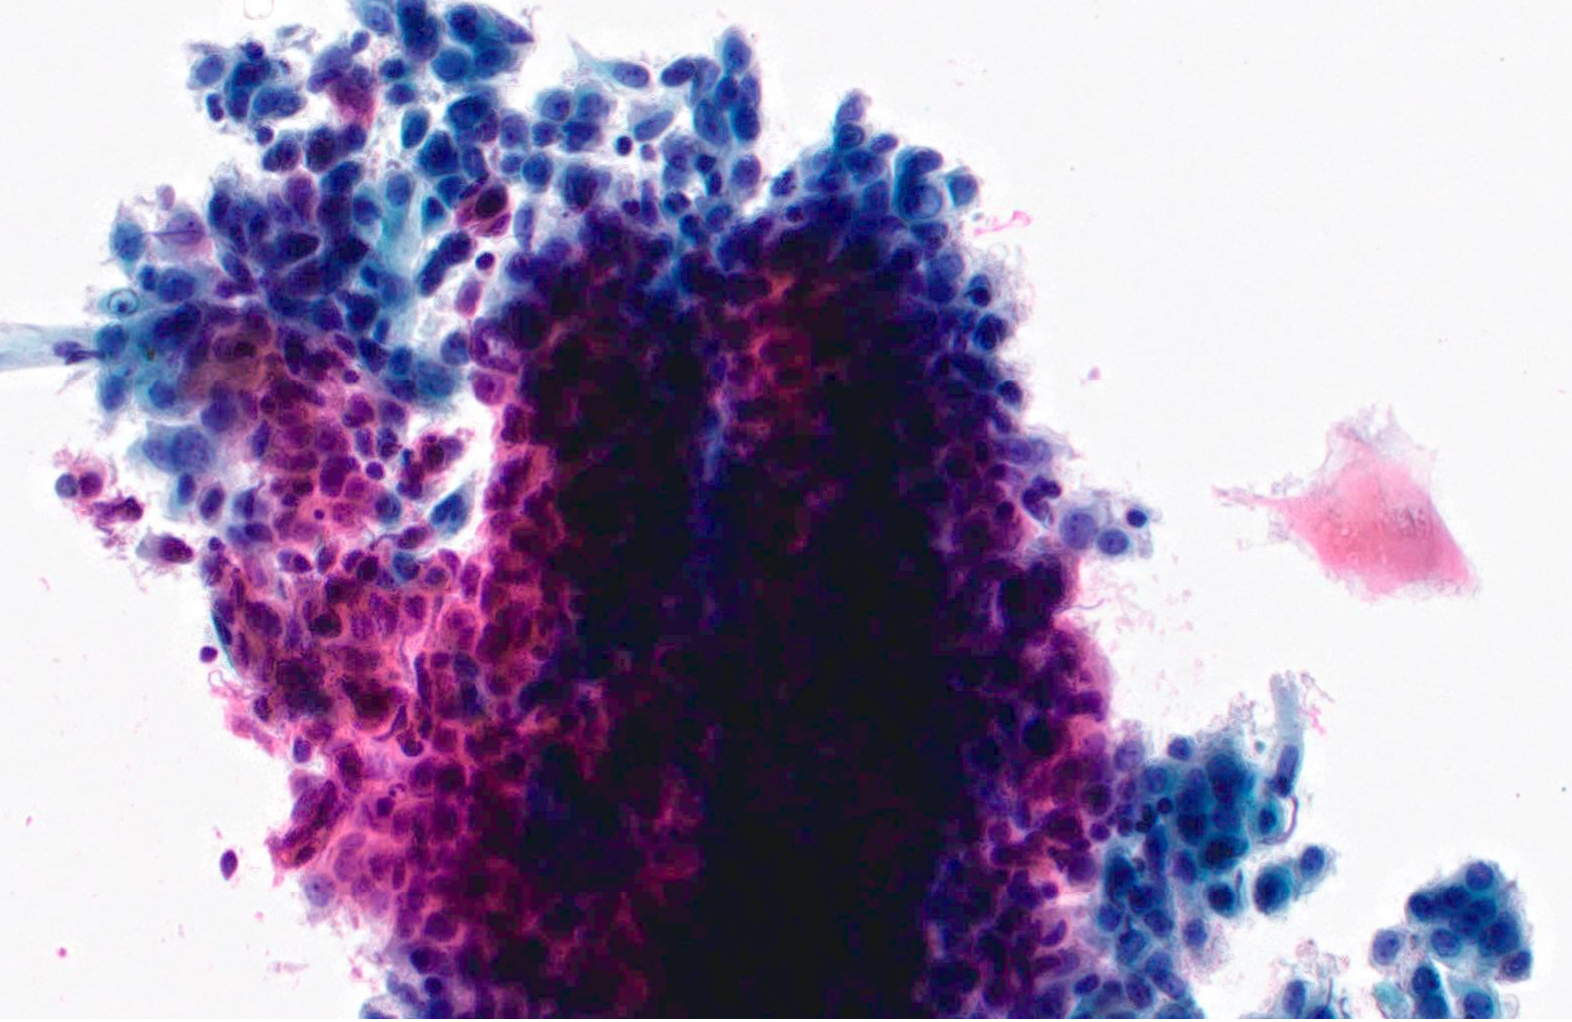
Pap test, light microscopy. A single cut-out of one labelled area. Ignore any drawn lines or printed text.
Finding: high-grade squamous intraepithelial lesion (HSIL)
Category: epithelial cell abnormality, squamous